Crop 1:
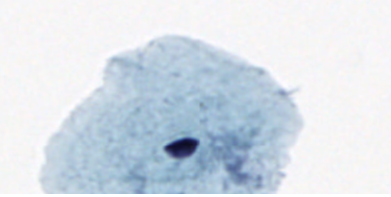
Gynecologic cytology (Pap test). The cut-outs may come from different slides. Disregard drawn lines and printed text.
Superficial squamous cell(s). Category: normal cellular component.
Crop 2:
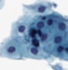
Intermediate squamous cell(s). Category: normal cellular component.
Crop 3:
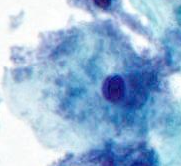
Shift in flora suggestive of bacterial vaginosis.
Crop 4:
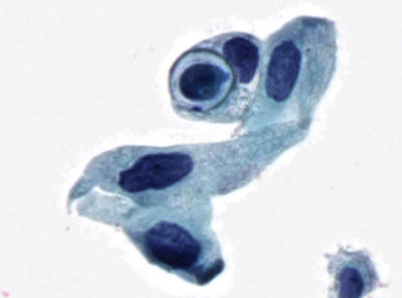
This shows squamous cell carcinoma.
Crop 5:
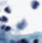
Read as Trichomonas vaginalis.
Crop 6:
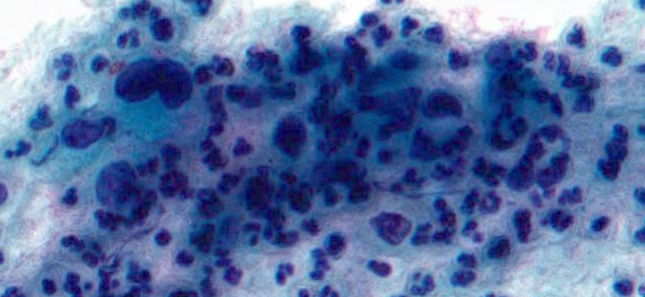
The finding here is squamous cell carcinoma.